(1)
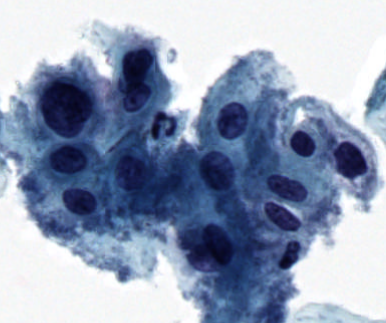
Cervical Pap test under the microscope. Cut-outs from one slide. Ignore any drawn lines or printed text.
HSIL. Category: epithelial cell abnormality, squamous.
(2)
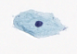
Intermediate squamous cell(s). Category: normal cellular component.